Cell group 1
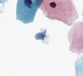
Pap test, light microscopy.
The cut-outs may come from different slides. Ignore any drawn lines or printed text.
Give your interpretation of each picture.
Seen here: Trichomonas vaginalis (category: organism).
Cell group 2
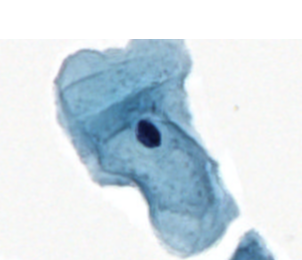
This shows intermediate squamous cell(s).
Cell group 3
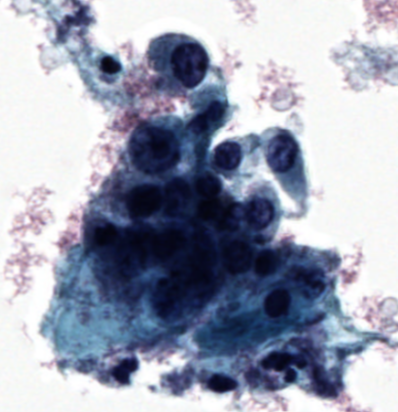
Seen here: endocervical glandular cell(s) (category: normal cellular component).
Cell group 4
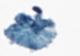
Interpretation: shift in flora suggestive of bacterial vaginosis.
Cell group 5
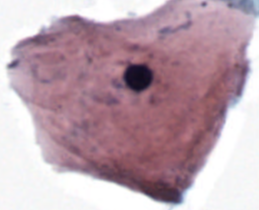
Read as superficial squamous cell(s).
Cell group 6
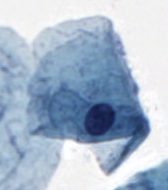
Intermediate squamous cell(s). Category: normal cellular component.